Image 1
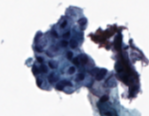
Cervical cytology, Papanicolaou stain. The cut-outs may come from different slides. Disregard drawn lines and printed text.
{"finding": "endocervical cell(s)", "category": "normal cellular component"}
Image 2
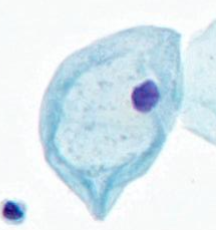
{"finding": "squamous cell(s) with a perinuclear halo"}
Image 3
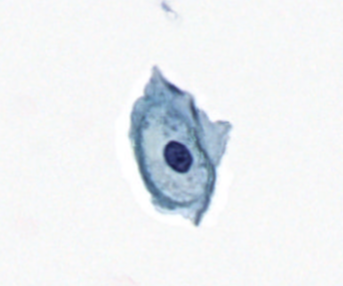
{"finding": "intermediate squamous cell(s)", "category": "normal cellular component"}
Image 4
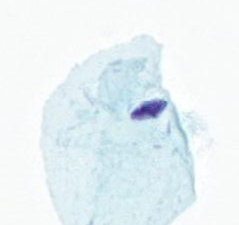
{"finding": "superficial squamous cell(s)", "category": "normal cellular component"}